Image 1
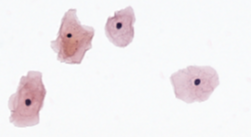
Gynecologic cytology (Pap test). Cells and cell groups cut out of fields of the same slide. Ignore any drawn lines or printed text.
The finding here is superficial squamous cell(s).
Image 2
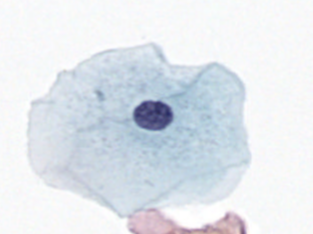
Interpretation: intermediate squamous cell(s).
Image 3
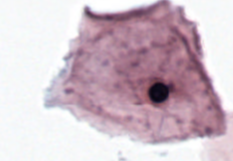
This shows superficial squamous cell(s).